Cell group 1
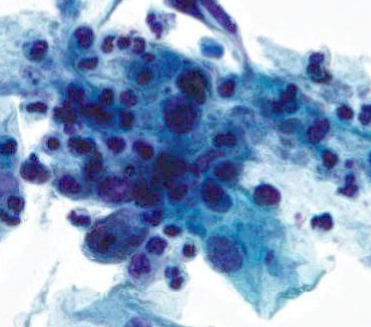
Pap test, light microscopy.
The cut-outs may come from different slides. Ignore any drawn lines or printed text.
ASC-H. Category: epithelial cell abnormality, squamous.
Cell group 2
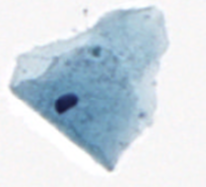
Interpretation: superficial squamous cell(s).
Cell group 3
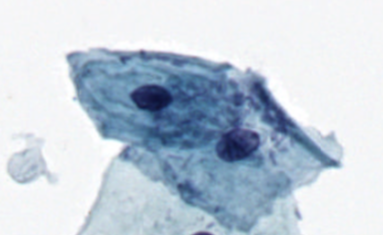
Intermediate squamous cell(s). Category: normal cellular component.